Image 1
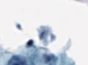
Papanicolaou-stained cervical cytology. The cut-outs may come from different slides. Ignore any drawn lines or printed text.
Trichomonas vaginalis. Category: organism.
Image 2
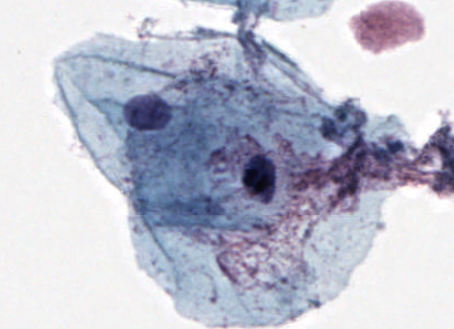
This shows Gardnerella vaginalis.
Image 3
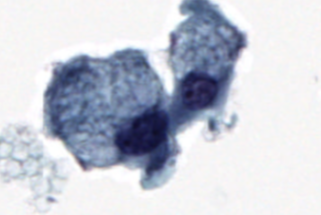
Interpretation: endocervical glandular cell(s).
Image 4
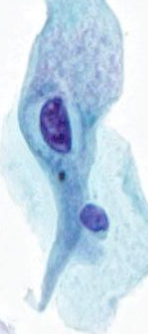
The finding here is ASC-H.
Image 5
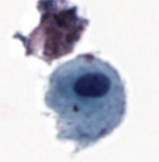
Read as squamous metaplasia.